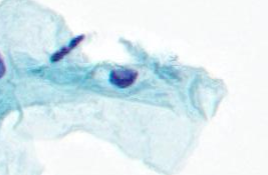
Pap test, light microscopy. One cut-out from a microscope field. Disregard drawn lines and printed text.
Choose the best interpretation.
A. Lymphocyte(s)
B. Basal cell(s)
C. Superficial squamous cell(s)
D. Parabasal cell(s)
C. Superficial squamous cell(s)